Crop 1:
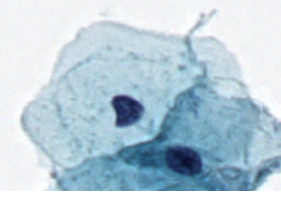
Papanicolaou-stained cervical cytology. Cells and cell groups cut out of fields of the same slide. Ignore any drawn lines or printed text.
Finding: intermediate squamous cell(s)
Category: normal cellular component
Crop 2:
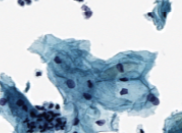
Finding: intermediate squamous cell(s)
Category: normal cellular component